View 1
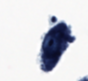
Papanicolaou-stained cervical cytology.
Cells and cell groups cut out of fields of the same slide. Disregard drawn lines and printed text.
Finding: Gardnerella vaginalis (shift in flora suggestive of bacterial vaginosis)
Category: organism
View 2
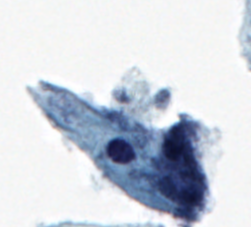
Finding: Gardnerella vaginalis (shift in flora suggestive of bacterial vaginosis)
Category: organism